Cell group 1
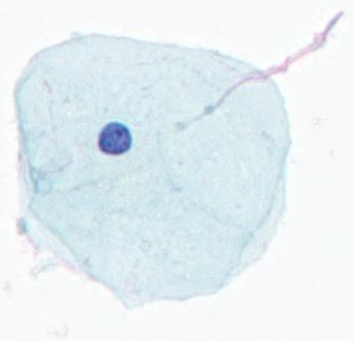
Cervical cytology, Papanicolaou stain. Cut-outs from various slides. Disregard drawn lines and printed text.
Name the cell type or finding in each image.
The finding here is intermediate squamous cell(s).
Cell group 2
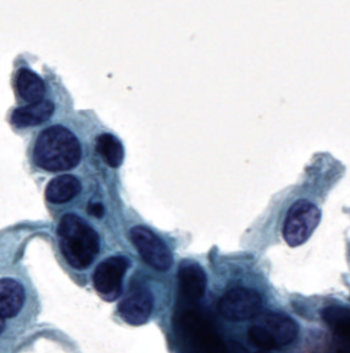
HSIL. Category: epithelial cell abnormality, squamous.
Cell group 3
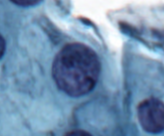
Seen here: ASC-US (category: epithelial cell abnormality, squamous).
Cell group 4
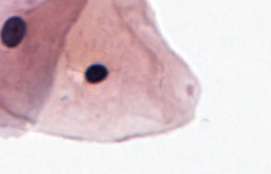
This shows superficial squamous cell(s).
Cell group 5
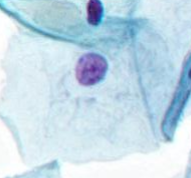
This shows intermediate squamous cell(s).
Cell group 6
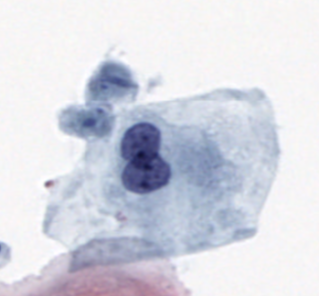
Intermediate squamous cell(s).
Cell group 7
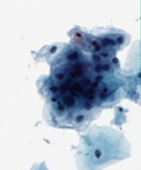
Squamous cell(s) with repair.
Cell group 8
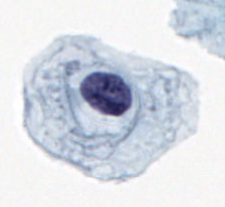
Low-grade squamous intraepithelial lesion (LSIL).